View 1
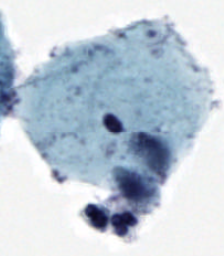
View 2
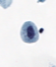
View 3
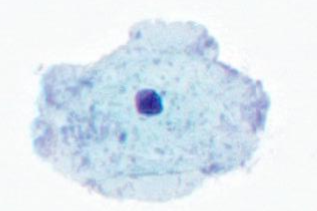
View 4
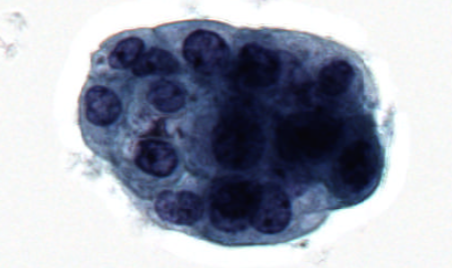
Papanicolaou-stained cervical cytology.
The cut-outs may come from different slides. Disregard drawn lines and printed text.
View 1: Gardnerella vaginalis (shift in flora suggestive of bacterial vaginosis)
View 2: squamous metaplasia
View 3: intermediate squamous cell(s)
View 4: atypical glandular cells, favor neoplastic